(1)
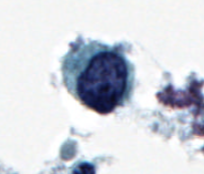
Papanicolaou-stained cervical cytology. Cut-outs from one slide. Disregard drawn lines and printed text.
HSIL.
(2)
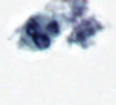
Interpretation: polymorphonuclear neutrophil(s).
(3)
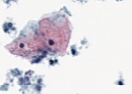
Seen here: superficial squamous cell(s) (category: normal cellular component).